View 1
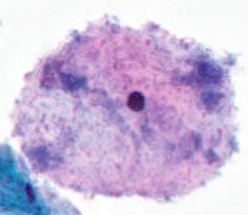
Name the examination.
Gynecologic cytology (Pap test).
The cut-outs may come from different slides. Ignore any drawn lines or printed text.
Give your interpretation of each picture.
This shows shift in flora suggestive of bacterial vaginosis.
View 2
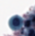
Basal cell(s). Category: normal cellular component.